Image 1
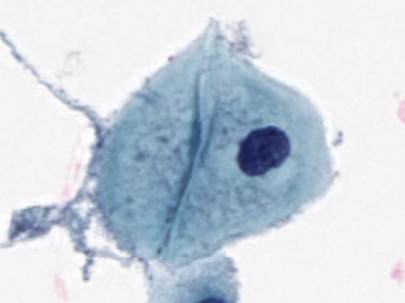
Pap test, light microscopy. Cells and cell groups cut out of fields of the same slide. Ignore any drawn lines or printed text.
Interpretation: intermediate squamous cell(s).
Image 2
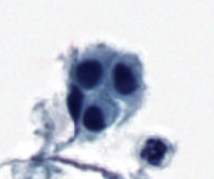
Atypical squamous cells, cannot exclude HSIL (ASC-H).